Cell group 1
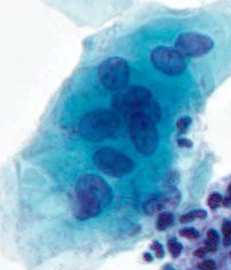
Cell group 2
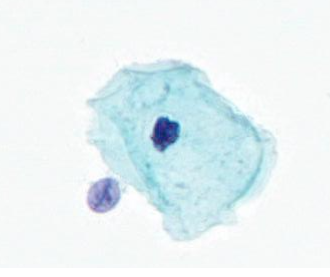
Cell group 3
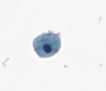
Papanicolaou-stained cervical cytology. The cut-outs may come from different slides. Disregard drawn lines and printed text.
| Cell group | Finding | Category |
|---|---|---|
| 1 | squamous metaplasia | non-neoplastic finding |
| 2 | atypical squamous cells of undetermined significance (ASC-US) | epithelial cell abnormality, squamous |
| 3 | parabasal cell(s) | normal cellular component |